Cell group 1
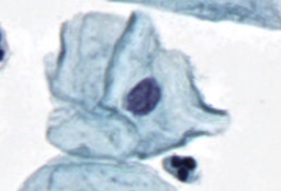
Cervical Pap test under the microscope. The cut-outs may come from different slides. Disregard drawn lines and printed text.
Intermediate squamous cell(s). Category: normal cellular component.
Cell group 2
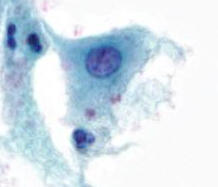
Interpretation: squamous metaplasia.
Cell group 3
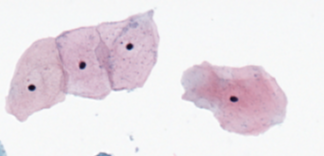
Superficial squamous cell(s).
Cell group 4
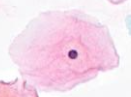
Interpretation: superficial squamous cell(s).